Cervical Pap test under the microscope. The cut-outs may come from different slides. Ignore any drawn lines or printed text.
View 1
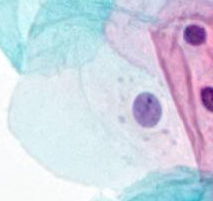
The finding here is superficial squamous cell(s).
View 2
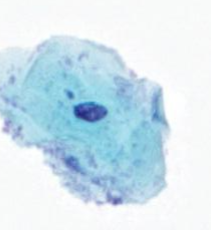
The finding here is intermediate squamous cell(s).
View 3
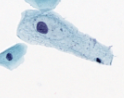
Read as intermediate squamous cell(s).
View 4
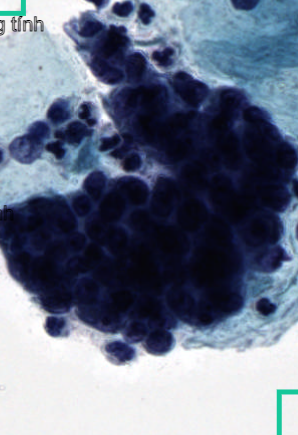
Atypical glandular cells, favor neoplastic (AGC-FN).
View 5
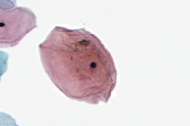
Read as superficial squamous cell(s).
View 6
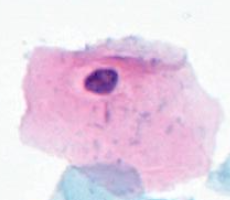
Superficial squamous cell(s). Category: normal cellular component.
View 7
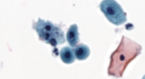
The finding here is parabasal cell(s).
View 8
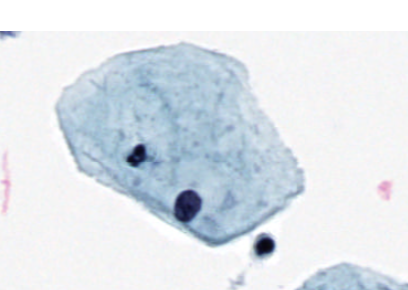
Seen here: intermediate squamous cell(s) (category: normal cellular component).